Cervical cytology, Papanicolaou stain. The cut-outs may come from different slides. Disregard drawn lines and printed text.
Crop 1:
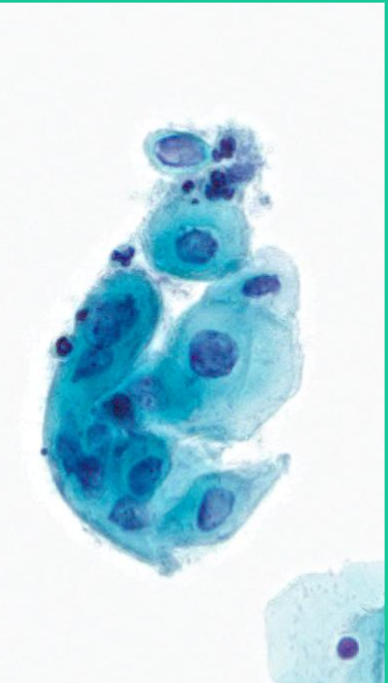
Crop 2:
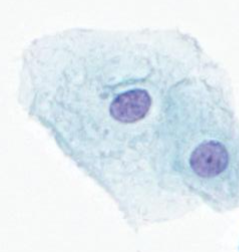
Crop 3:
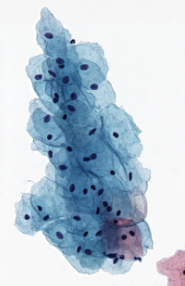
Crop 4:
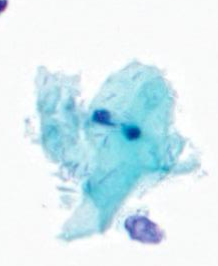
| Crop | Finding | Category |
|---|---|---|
| 1 | cellular changes consistent with herpes simplex virus | organism |
| 2 | intermediate squamous cell(s) | normal cellular component |
| 3 | superficial squamous cell(s) | normal cellular component |
| 4 | superficial squamous cell(s) | normal cellular component |